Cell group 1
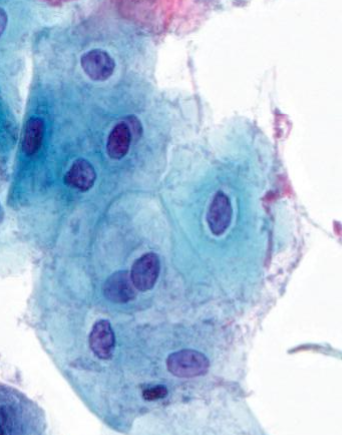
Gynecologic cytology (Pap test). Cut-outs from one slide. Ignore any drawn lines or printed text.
Finding: ASC-US
Category: epithelial cell abnormality, squamous
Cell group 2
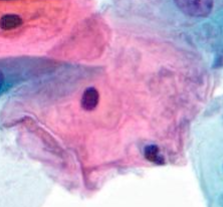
Finding: superficial squamous cell(s)
Category: normal cellular component
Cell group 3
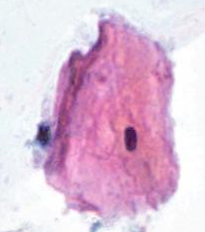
Finding: superficial squamous cell(s)
Category: normal cellular component
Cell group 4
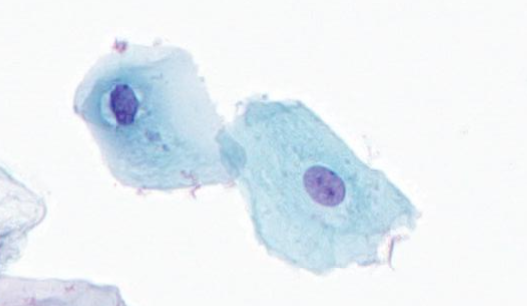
Finding: intermediate squamous cell(s)
Category: normal cellular component
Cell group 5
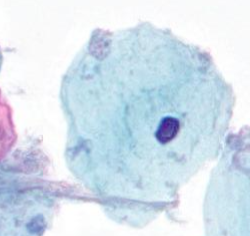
Finding: superficial squamous cell(s)
Category: normal cellular component
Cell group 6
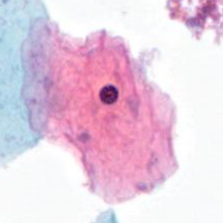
Finding: superficial squamous cell(s)
Category: normal cellular component
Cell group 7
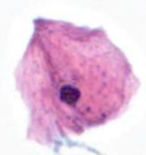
Finding: superficial squamous cell(s)
Category: normal cellular component
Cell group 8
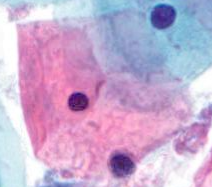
Finding: superficial squamous cell(s)
Category: normal cellular component